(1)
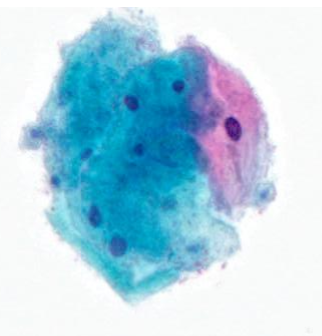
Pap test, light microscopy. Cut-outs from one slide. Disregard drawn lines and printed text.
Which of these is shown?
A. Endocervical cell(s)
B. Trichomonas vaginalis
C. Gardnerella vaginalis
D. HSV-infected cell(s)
B. Trichomonas vaginalis
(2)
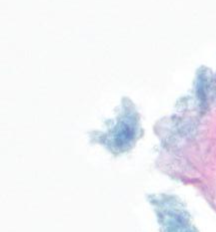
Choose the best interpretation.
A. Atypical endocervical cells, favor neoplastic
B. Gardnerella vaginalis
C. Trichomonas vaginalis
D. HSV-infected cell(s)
C. Trichomonas vaginalis
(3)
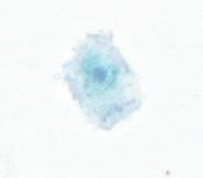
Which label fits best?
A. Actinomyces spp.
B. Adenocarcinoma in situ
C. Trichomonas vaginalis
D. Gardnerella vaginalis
C. Trichomonas vaginalis